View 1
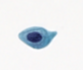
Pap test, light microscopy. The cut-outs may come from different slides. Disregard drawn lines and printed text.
Read as low-grade squamous intraepithelial lesion (LSIL).
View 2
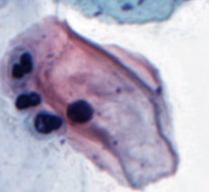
Interpretation: superficial squamous cell(s).
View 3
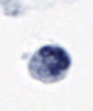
Polymorphonuclear neutrophil(s).
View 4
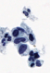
Seen here: HSIL (category: epithelial cell abnormality, squamous).
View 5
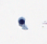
Polymorphonuclear neutrophil(s).